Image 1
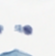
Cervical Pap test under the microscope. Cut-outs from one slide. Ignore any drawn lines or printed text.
Finding: Trichomonas vaginalis
Category: organism
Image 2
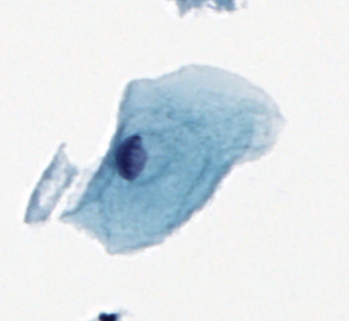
Finding: intermediate squamous cell(s)
Category: normal cellular component
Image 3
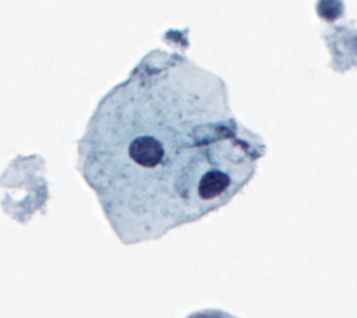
Finding: intermediate squamous cell(s)
Category: normal cellular component
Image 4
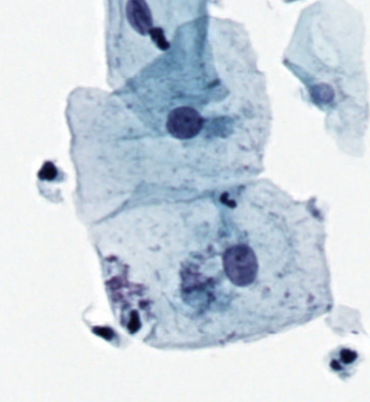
Finding: intermediate squamous cell(s)
Category: normal cellular component
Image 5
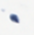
Finding: Trichomonas vaginalis
Category: organism
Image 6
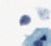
Finding: Trichomonas vaginalis
Category: organism
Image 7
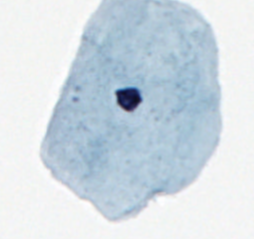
Finding: superficial squamous cell(s)
Category: normal cellular component
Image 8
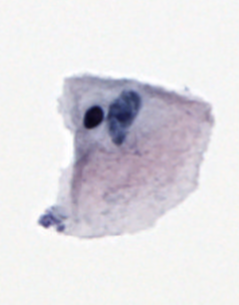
Finding: superficial squamous cell(s)
Category: normal cellular component